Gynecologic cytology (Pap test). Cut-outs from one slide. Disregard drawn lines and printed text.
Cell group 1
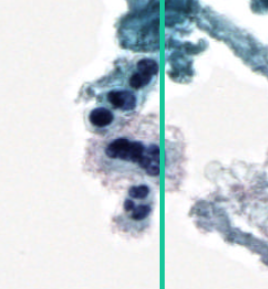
Interpretation: polymorphonuclear neutrophil(s).
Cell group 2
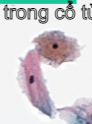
Read as superficial squamous cell(s).
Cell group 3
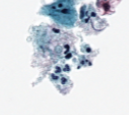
Read as polymorphonuclear neutrophil(s).
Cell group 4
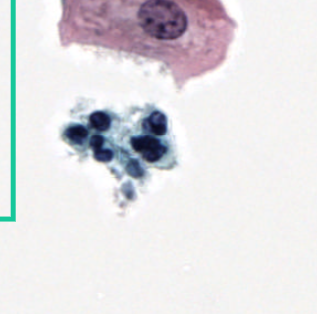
The finding here is polymorphonuclear neutrophil(s).
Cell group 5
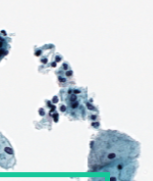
Read as polymorphonuclear neutrophil(s).